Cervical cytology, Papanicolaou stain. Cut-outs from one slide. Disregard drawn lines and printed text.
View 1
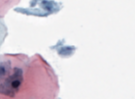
Read as Trichomonas vaginalis.
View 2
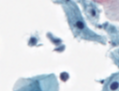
Seen here: Trichomonas vaginalis (category: organism).
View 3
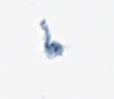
The finding here is Trichomonas vaginalis.
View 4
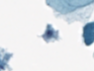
Seen here: Trichomonas vaginalis (category: organism).
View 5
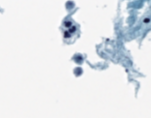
The finding here is Trichomonas vaginalis.